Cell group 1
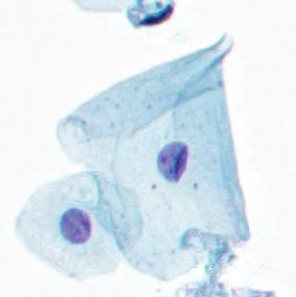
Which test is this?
Cervical Pap test under the microscope.
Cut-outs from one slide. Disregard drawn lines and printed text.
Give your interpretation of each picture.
Read as intermediate squamous cell(s).
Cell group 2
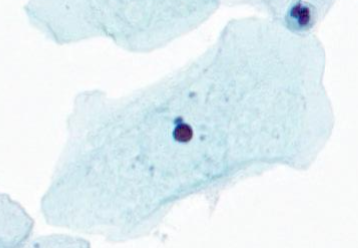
Superficial squamous cell(s).
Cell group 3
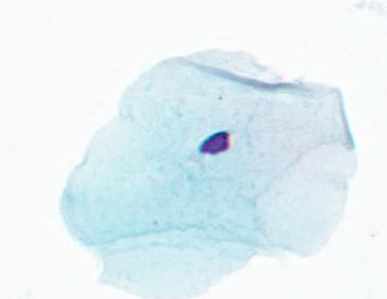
The finding here is superficial squamous cell(s).